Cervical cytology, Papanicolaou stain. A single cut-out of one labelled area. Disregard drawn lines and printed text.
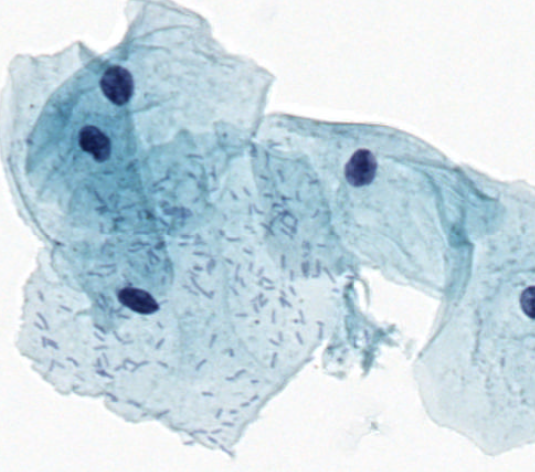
Intermediate squamous cell(s). Category: normal cellular component.